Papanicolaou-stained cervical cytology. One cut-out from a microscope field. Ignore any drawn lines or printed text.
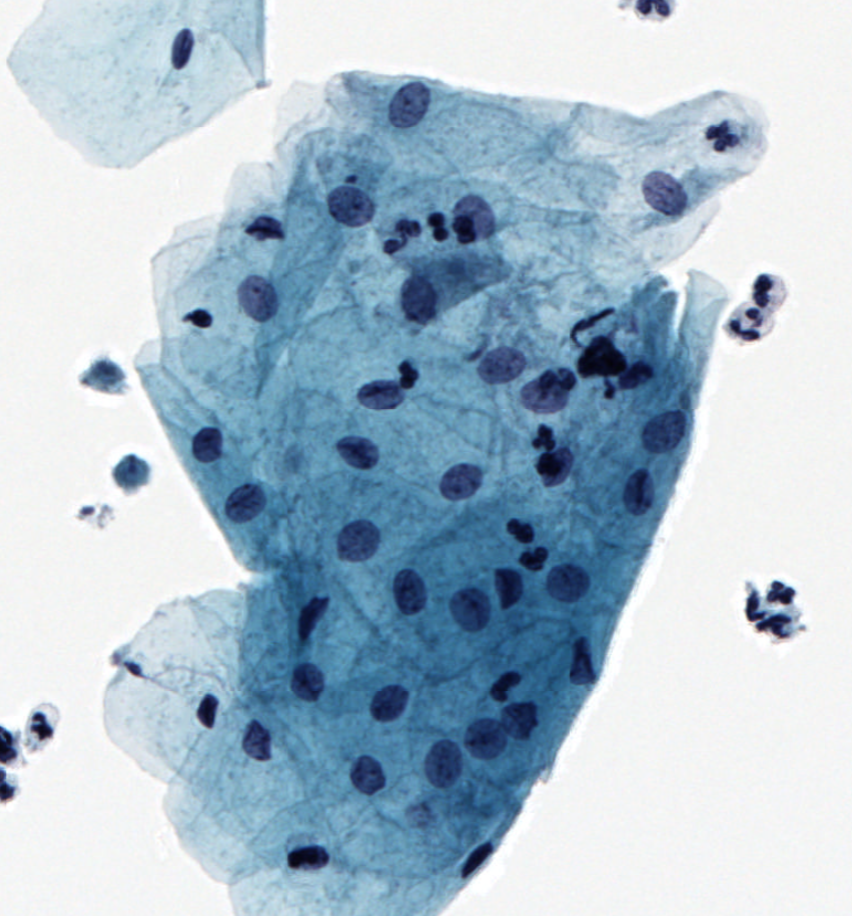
Finding: intermediate squamous cell(s)
Category: normal cellular component